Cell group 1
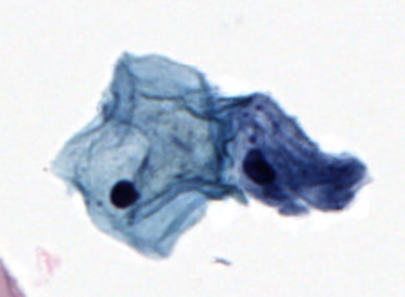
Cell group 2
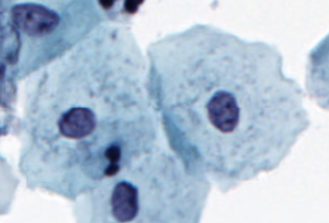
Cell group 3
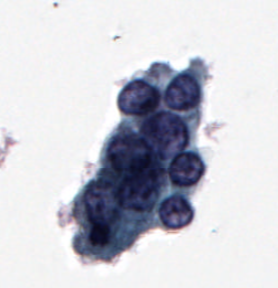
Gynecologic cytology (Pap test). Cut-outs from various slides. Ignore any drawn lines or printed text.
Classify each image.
Cell group 1: superficial squamous cell(s)
Cell group 2: intermediate squamous cell(s)
Cell group 3: endometrial adenocarcinoma